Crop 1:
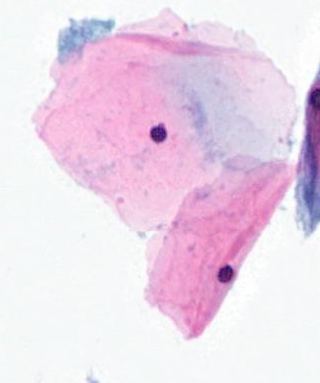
Cervical Pap test under the microscope.
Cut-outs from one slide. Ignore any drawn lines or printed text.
{"finding": "superficial squamous cell(s)", "category": "normal cellular component"}
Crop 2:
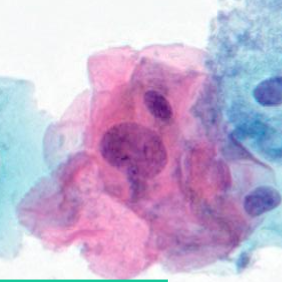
{"finding": "ASC-US", "category": "epithelial cell abnormality, squamous"}
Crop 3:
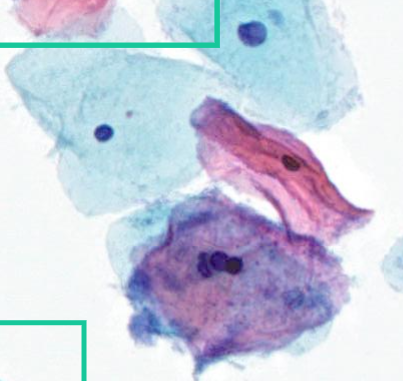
{"finding": "superficial squamous cell(s)", "category": "normal cellular component"}
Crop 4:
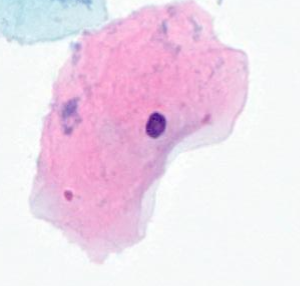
{"finding": "superficial squamous cell(s)", "category": "normal cellular component"}
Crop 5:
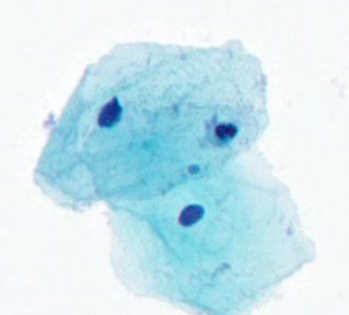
{"finding": "intermediate squamous cell(s)", "category": "normal cellular component"}
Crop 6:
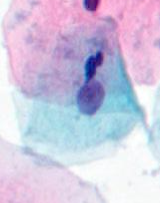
{"finding": "intermediate squamous cell(s)", "category": "normal cellular component"}